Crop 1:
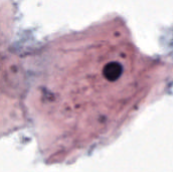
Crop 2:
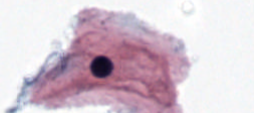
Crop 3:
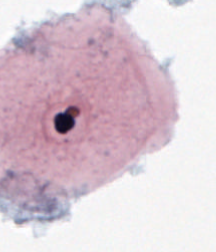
Cervical cytology, Papanicolaou stain.
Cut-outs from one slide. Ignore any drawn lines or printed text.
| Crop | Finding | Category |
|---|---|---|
| 1 | superficial squamous cell(s) | normal cellular component |
| 2 | superficial squamous cell(s) | normal cellular component |
| 3 | superficial squamous cell(s) | normal cellular component |